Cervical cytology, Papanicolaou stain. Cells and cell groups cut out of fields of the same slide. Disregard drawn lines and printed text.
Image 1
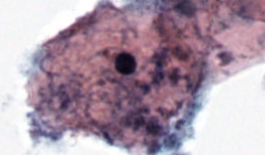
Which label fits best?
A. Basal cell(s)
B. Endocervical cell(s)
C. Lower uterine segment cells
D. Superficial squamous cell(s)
D. Superficial squamous cell(s)
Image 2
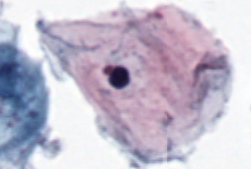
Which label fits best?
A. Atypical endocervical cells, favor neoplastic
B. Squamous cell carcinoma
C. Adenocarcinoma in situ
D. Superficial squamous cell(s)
D. Superficial squamous cell(s)
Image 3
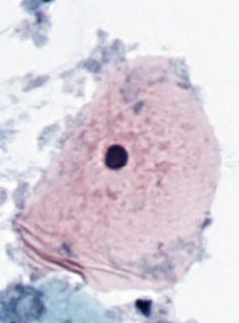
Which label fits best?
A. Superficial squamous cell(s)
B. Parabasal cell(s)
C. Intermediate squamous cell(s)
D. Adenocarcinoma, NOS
A. Superficial squamous cell(s)